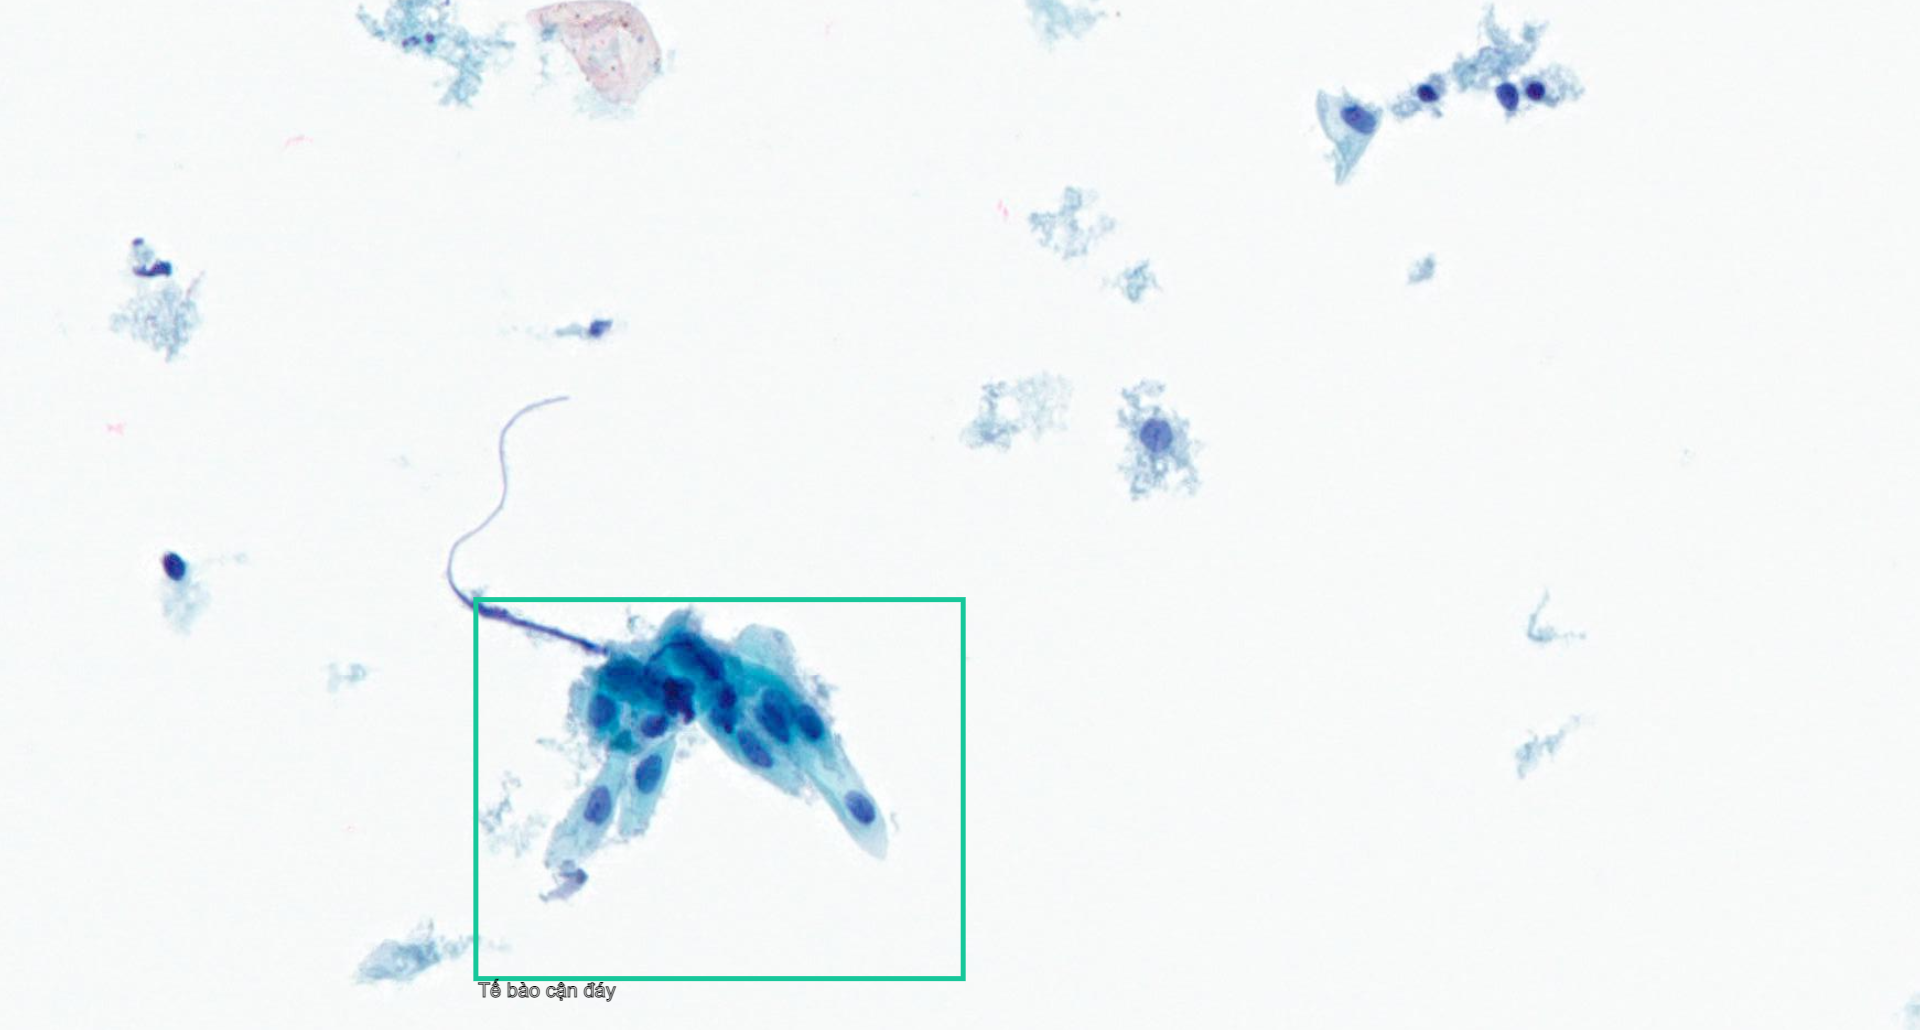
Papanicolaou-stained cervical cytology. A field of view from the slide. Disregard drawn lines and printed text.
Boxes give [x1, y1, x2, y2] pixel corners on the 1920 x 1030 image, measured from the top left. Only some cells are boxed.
- [476, 600, 963, 979]: parabasal cell(s)
- [1275, 51, 1446, 243]: parabasal cell(s)